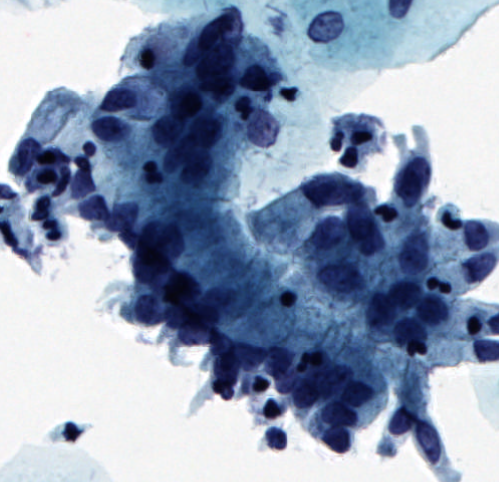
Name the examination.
Gynecologic cytology (Pap test).
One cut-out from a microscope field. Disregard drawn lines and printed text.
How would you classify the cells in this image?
Read as endocervical glandular cell(s).